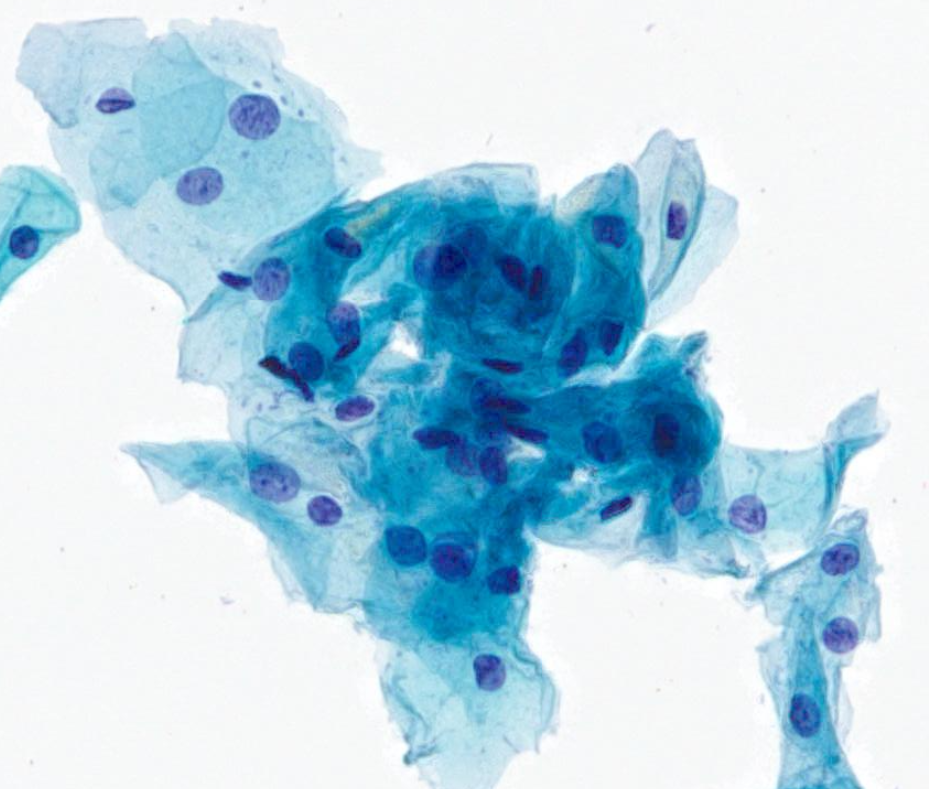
Gynecologic cytology (Pap test).
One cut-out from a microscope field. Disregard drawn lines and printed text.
Intermediate squamous cell(s).